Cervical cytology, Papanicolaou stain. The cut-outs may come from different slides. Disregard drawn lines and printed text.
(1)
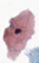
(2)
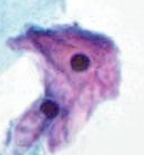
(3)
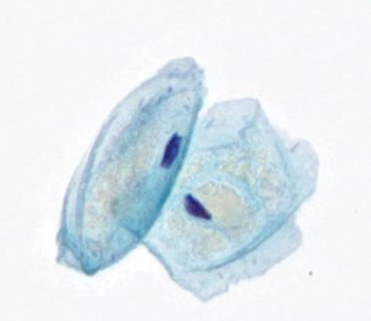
Image 1: superficial squamous cell(s)
Image 2: superficial squamous cell(s)
Image 3: superficial squamous cell(s)